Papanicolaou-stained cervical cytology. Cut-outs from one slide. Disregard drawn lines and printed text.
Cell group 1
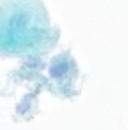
Seen here: Trichomonas vaginalis (category: organism).
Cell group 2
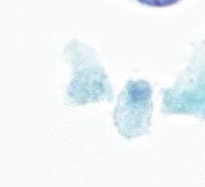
Interpretation: Trichomonas vaginalis.
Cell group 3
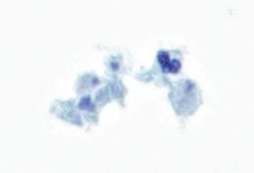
Read as Trichomonas vaginalis.
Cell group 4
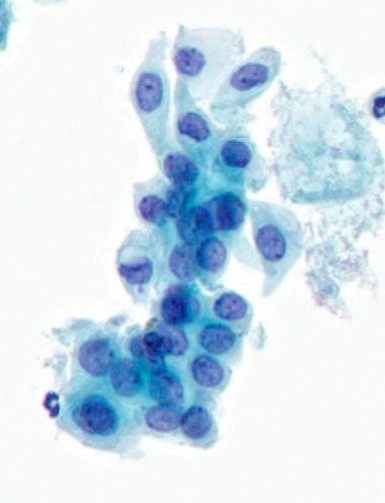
Squamous metaplasia. Category: non-neoplastic finding.
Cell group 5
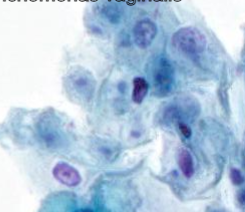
Trichomonas vaginalis.